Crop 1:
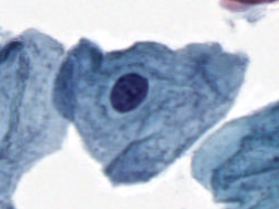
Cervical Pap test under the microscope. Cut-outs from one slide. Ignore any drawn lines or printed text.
Read as atypical squamous cells of undetermined significance (ASC-US).
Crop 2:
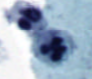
Read as neutrophil(s).
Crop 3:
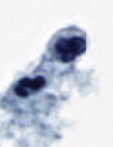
Neutrophil(s).
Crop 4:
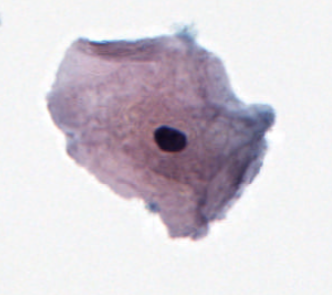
The finding here is superficial squamous cell(s).
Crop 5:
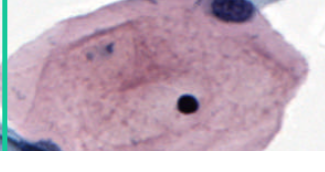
Read as superficial squamous cell(s).
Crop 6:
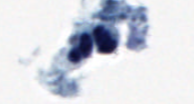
The finding here is neutrophil(s).